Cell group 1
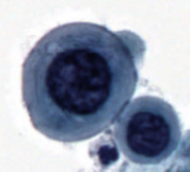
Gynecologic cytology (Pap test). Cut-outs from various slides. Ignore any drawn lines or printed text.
Read as atypical squamous cells, cannot exclude HSIL (ASC-H).
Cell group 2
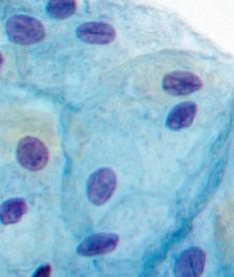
The finding here is intermediate squamous cell(s).
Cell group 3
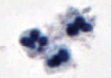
Interpretation: polymorphonuclear neutrophil(s).